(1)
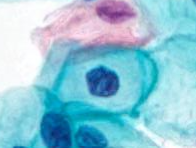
Papanicolaou-stained cervical cytology.
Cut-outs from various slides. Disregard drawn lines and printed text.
Low-grade squamous intraepithelial lesion (LSIL). Category: epithelial cell abnormality, squamous.
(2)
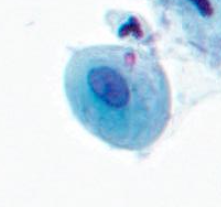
Read as squamous metaplasia.